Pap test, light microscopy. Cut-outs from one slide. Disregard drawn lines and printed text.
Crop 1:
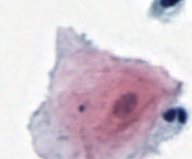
This shows superficial squamous cell(s).
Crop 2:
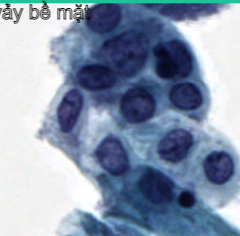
Atypical squamous cells, cannot exclude HSIL (ASC-H). Category: epithelial cell abnormality, squamous.